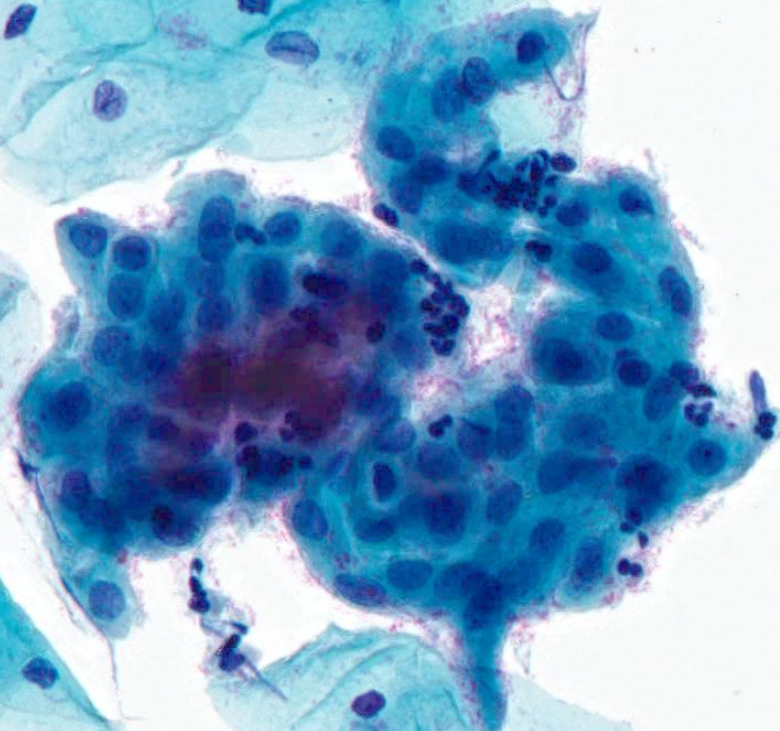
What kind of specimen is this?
Cervical cytology, Papanicolaou stain.
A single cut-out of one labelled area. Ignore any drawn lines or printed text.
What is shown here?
Squamous metaplasia. Category: non-neoplastic finding.